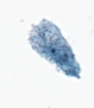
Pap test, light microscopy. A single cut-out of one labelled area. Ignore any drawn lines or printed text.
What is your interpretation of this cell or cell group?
Read as shift in flora suggestive of bacterial vaginosis.